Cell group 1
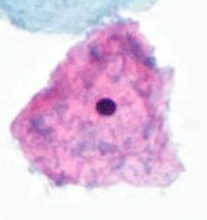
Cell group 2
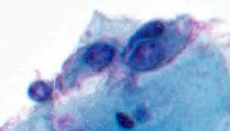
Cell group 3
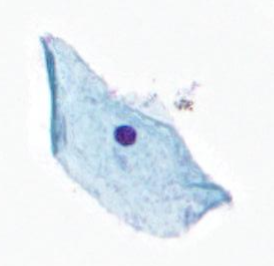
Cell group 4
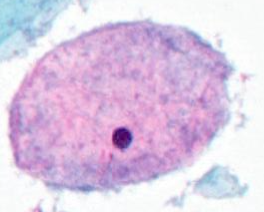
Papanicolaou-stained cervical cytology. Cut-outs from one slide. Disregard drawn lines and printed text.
Cell group 1: Gardnerella vaginalis (shift in flora suggestive of bacterial vaginosis)
Cell group 2: squamous metaplasia
Cell group 3: superficial squamous cell(s)
Cell group 4: superficial squamous cell(s)